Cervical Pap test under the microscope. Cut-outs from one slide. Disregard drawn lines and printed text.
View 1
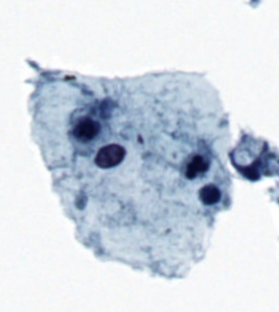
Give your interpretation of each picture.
This shows intermediate squamous cell(s).
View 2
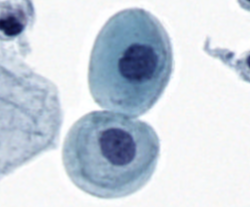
Seen here: squamous metaplasia (category: non-neoplastic finding).
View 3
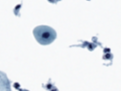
Seen here: squamous metaplasia (category: non-neoplastic finding).
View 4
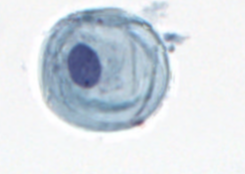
Seen here: intermediate squamous cell(s) (category: normal cellular component).
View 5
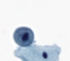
Squamous metaplasia. Category: non-neoplastic finding.
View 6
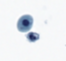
Squamous metaplasia. Category: non-neoplastic finding.
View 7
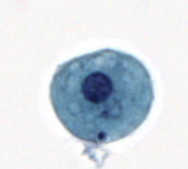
Seen here: squamous metaplasia (category: non-neoplastic finding).
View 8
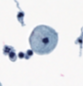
This shows parabasal cell(s).